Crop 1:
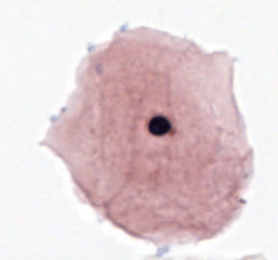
Pap test, light microscopy.
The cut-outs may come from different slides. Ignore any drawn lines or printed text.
Finding: superficial squamous cell(s)
Category: normal cellular component
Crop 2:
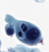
Finding: atypical squamous cells, cannot exclude HSIL (ASC-H)
Category: epithelial cell abnormality, squamous
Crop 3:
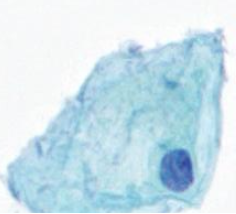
Finding: intermediate squamous cell(s)
Category: normal cellular component
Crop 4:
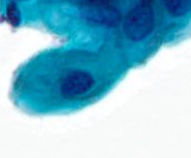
Finding: squamous metaplasia
Category: non-neoplastic finding